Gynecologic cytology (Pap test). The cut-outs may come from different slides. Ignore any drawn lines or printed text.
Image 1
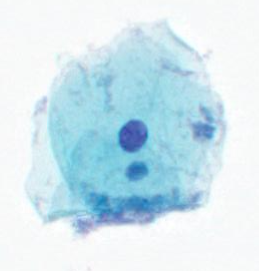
Finding: intermediate squamous cell(s)
Category: normal cellular component
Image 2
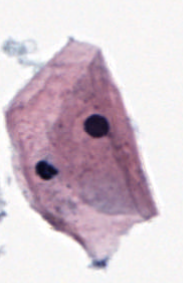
Finding: superficial squamous cell(s)
Category: normal cellular component
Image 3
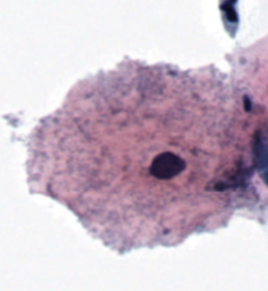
Finding: superficial squamous cell(s)
Category: normal cellular component